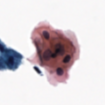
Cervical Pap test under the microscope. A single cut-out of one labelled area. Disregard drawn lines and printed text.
This shows keratotic change.